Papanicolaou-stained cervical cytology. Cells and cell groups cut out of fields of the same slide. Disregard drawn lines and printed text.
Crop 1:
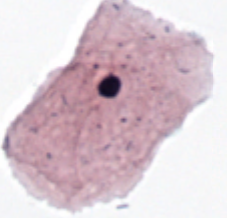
Interpretation: superficial squamous cell(s).
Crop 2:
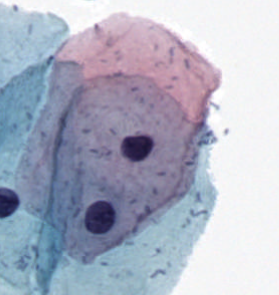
Superficial squamous cell(s).
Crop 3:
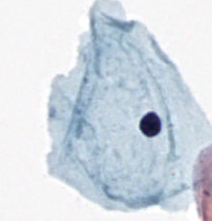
Superficial squamous cell(s).
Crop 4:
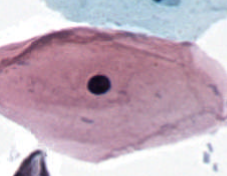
Seen here: superficial squamous cell(s) (category: normal cellular component).
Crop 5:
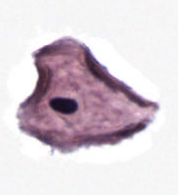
Superficial squamous cell(s). Category: normal cellular component.
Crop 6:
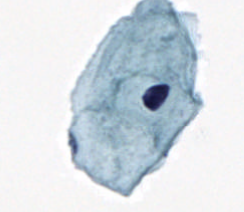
This shows superficial squamous cell(s).
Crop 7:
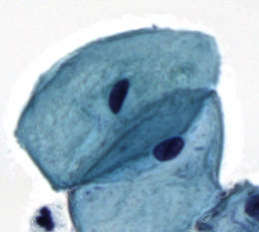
This shows superficial squamous cell(s).
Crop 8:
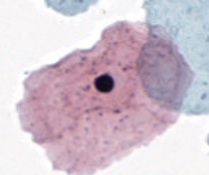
Superficial squamous cell(s). Category: normal cellular component.